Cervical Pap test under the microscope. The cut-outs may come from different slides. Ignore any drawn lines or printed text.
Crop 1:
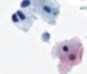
{"finding": "Trichomonas vaginalis", "category": "organism"}
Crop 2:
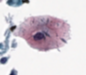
{"finding": "superficial squamous cell(s)", "category": "normal cellular component"}
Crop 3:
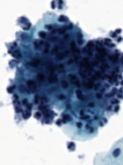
{"finding": "neutrophil(s)"}
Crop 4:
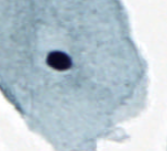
{"finding": "superficial squamous cell(s)", "category": "normal cellular component"}
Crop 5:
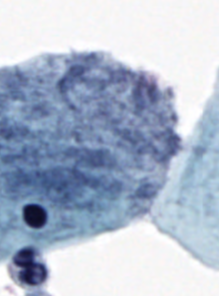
{"finding": "Gardnerella vaginalis", "category": "organism"}
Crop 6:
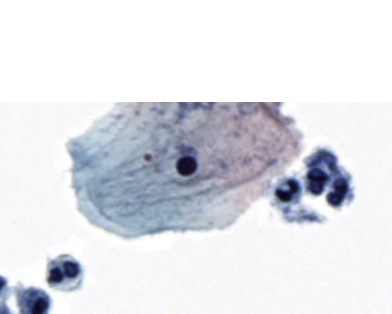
{"finding": "Gardnerella vaginalis", "category": "organism"}
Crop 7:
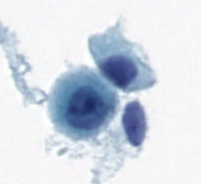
{"finding": "parabasal cell(s)", "category": "normal cellular component"}
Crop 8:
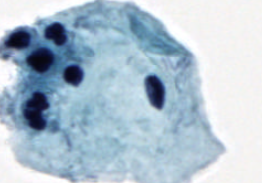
{"finding": "superficial squamous cell(s)", "category": "normal cellular component"}